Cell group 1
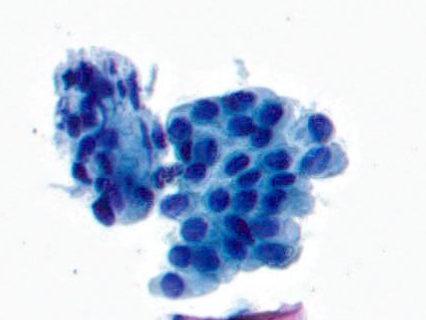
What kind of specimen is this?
Cervical cytology, Papanicolaou stain.
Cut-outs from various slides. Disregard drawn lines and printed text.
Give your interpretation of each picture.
The finding here is endocervical glandular cell(s).
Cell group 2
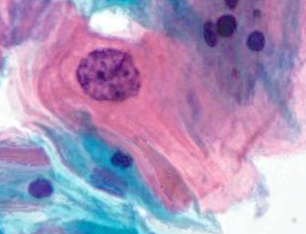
Read as ASC-US.
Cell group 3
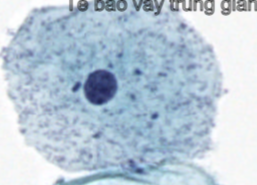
Interpretation: intermediate squamous cell(s).
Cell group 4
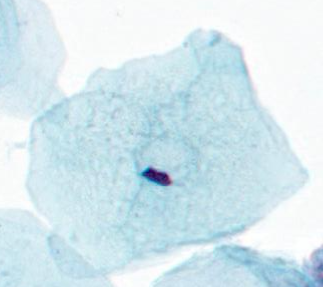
Interpretation: superficial squamous cell(s).
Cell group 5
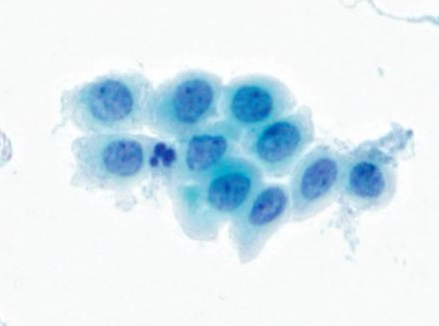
Parabasal cell(s).
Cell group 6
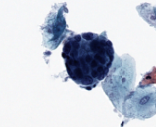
Endometrial cells.